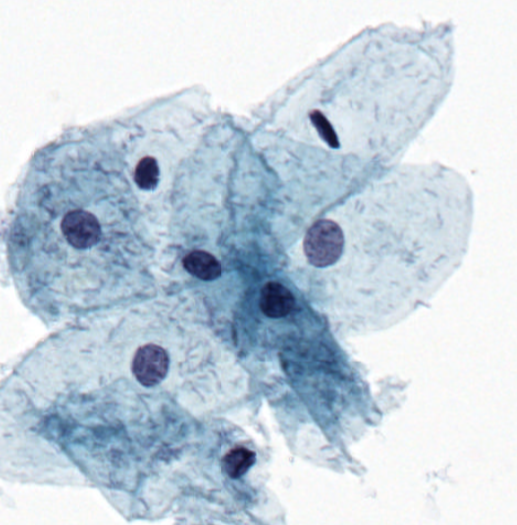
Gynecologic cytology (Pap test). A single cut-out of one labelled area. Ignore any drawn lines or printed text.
Intermediate squamous cell(s). Category: normal cellular component.